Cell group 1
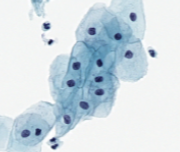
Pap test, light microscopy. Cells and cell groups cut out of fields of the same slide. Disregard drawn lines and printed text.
{"finding": "intermediate squamous cell(s)", "category": "normal cellular component"}
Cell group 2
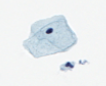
{"finding": "intermediate squamous cell(s)", "category": "normal cellular component"}
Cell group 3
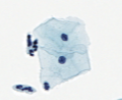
{"finding": "intermediate squamous cell(s)", "category": "normal cellular component"}